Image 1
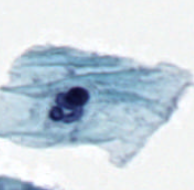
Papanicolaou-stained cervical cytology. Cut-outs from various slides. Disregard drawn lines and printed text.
Superficial squamous cell(s).
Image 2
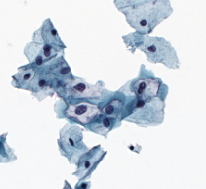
The finding here is ASC-US.
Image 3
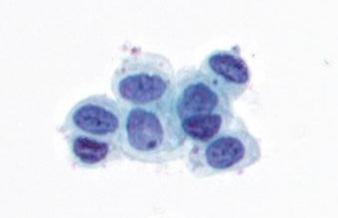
This shows high-grade squamous intraepithelial lesion (HSIL).
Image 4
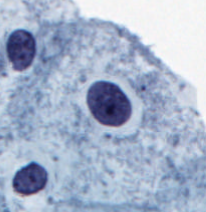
The finding here is squamous cell(s) with a perinuclear halo.
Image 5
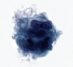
Interpretation: high-grade squamous intraepithelial lesion (HSIL).
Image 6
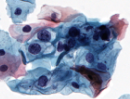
This shows LSIL.